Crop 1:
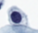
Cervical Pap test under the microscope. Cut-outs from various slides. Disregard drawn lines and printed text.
Finding: atypical squamous cells, cannot exclude HSIL (ASC-H)
Category: epithelial cell abnormality, squamous
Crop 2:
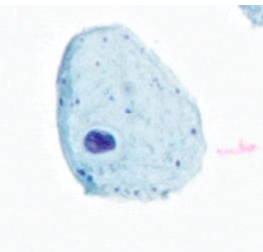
Finding: superficial squamous cell(s)
Category: normal cellular component
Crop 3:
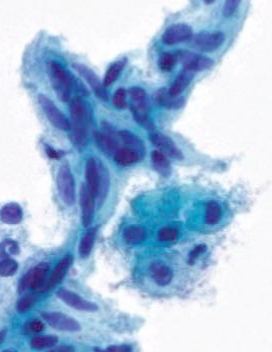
Finding: endocervical glandular cell(s)
Category: normal cellular component